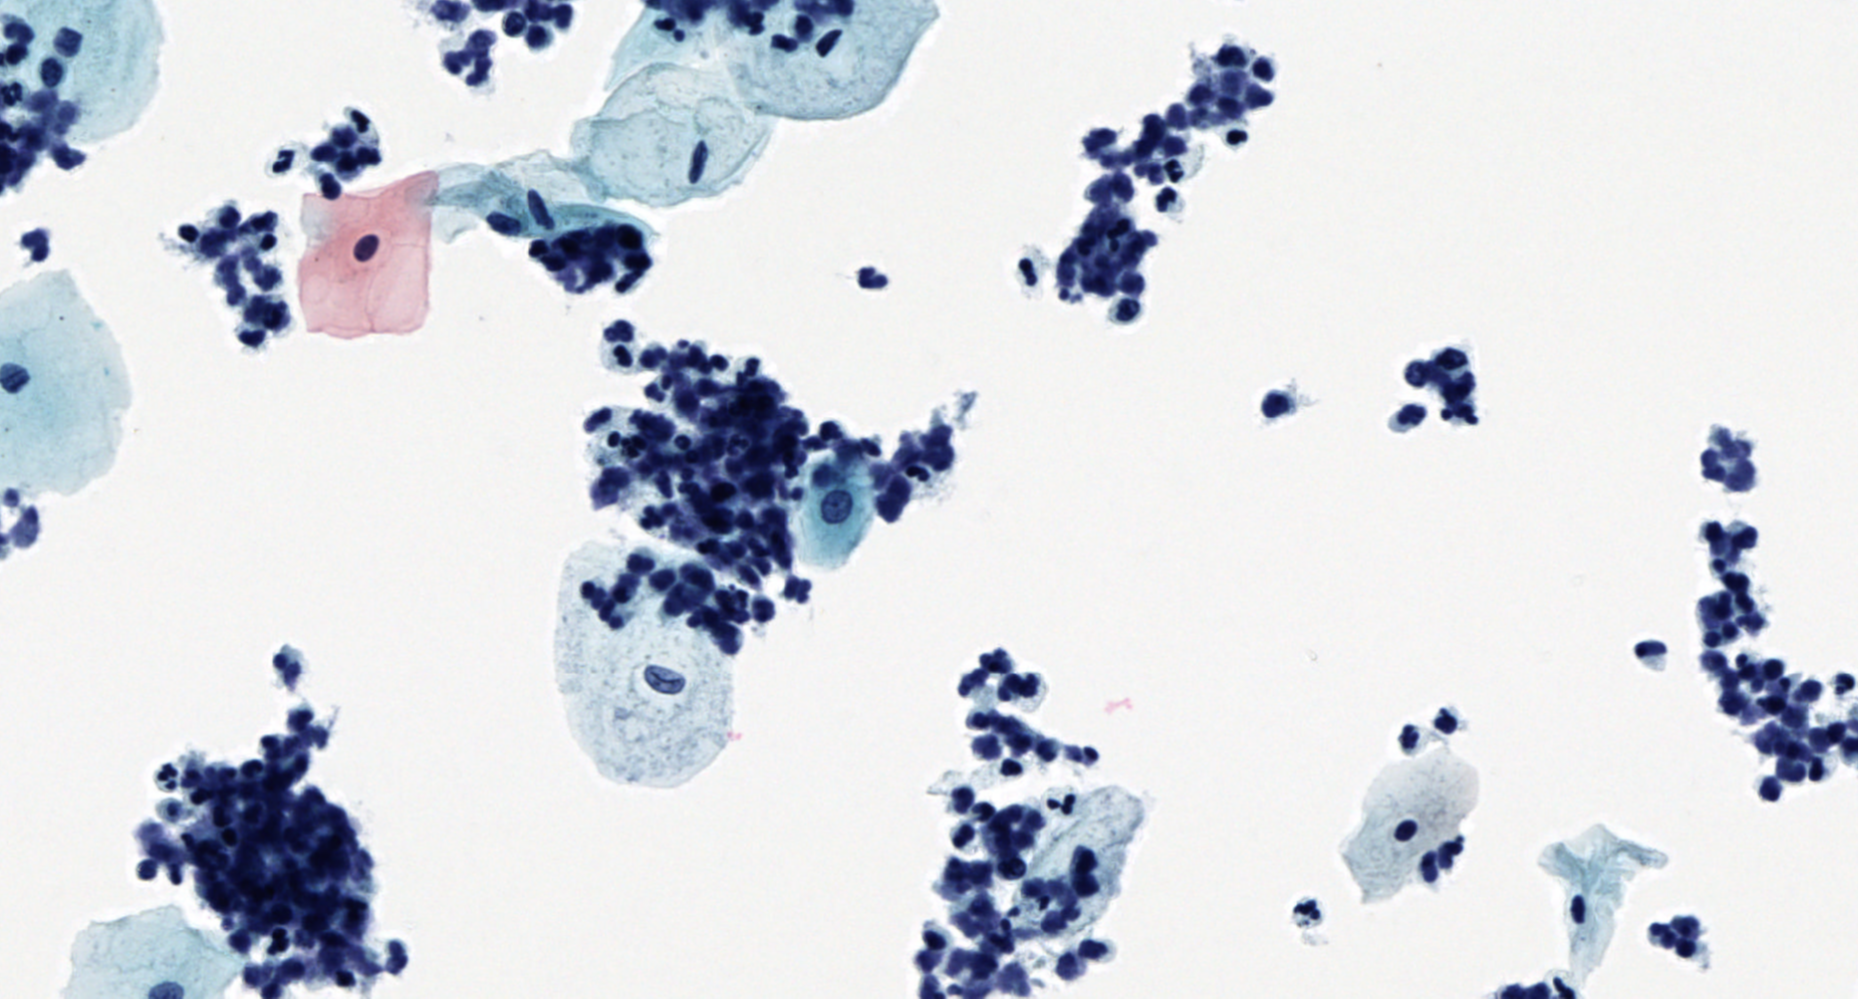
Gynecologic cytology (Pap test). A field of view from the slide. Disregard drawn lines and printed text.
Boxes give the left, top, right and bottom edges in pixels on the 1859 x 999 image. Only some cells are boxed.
1. Intermediate squamous cell(s): left=0, top=225, right=157, bottom=522
2. Intermediate squamous cell(s): left=778, top=413, right=928, bottom=649
3. Superficial squamous cell(s): left=1313, top=712, right=1485, bottom=935
4. Superficial squamous cell(s): left=1527, top=793, right=1673, bottom=999